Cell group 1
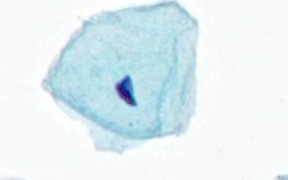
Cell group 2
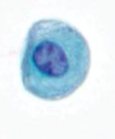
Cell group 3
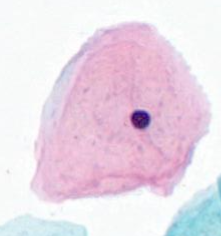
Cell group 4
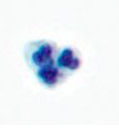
Gynecologic cytology (Pap test).
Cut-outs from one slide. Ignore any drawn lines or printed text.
Cell group 1: superficial squamous cell(s)
Cell group 2: parabasal cell(s)
Cell group 3: superficial squamous cell(s)
Cell group 4: neutrophil(s)